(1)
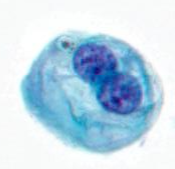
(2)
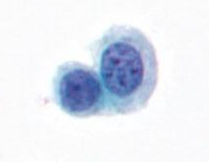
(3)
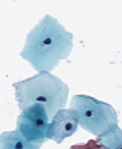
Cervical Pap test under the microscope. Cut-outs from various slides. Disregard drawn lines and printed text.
Image 1: ASC-US
Image 2: high-grade squamous intraepithelial lesion (HSIL)
Image 3: intermediate squamous cell(s)